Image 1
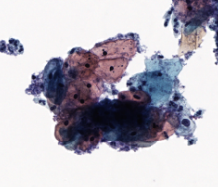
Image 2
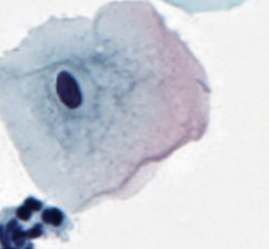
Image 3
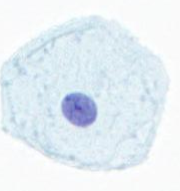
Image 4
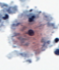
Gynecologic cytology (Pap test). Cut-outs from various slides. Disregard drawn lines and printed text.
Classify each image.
Image 1: superficial squamous cell(s)
Image 2: superficial squamous cell(s)
Image 3: intermediate squamous cell(s)
Image 4: Gardnerella vaginalis